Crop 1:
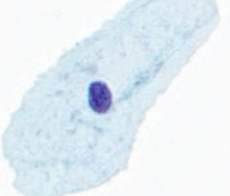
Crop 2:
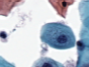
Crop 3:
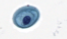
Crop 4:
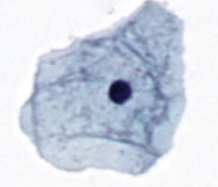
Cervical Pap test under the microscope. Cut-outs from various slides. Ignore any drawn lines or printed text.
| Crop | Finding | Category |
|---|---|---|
| 1 | intermediate squamous cell(s) | normal cellular component |
| 2 | squamous metaplasia | non-neoplastic finding |
| 3 | parabasal cell(s) | normal cellular component |
| 4 | superficial squamous cell(s) | normal cellular component |